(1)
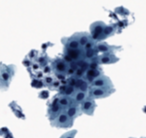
Papanicolaou-stained cervical cytology.
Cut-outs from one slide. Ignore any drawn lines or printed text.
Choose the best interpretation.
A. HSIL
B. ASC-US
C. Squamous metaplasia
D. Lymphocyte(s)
C. Squamous metaplasia
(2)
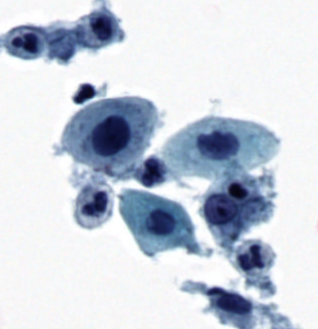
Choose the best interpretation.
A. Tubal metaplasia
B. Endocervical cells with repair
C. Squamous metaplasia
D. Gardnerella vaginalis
C. Squamous metaplasia